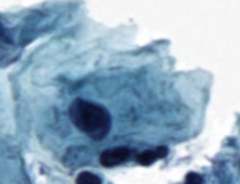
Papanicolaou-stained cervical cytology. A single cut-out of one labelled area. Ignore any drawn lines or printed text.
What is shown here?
Interpretation: intermediate squamous cell(s).